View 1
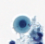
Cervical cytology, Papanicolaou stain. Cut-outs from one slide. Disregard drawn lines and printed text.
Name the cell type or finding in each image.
Parabasal cell(s).
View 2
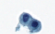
Parabasal cell(s). Category: normal cellular component.